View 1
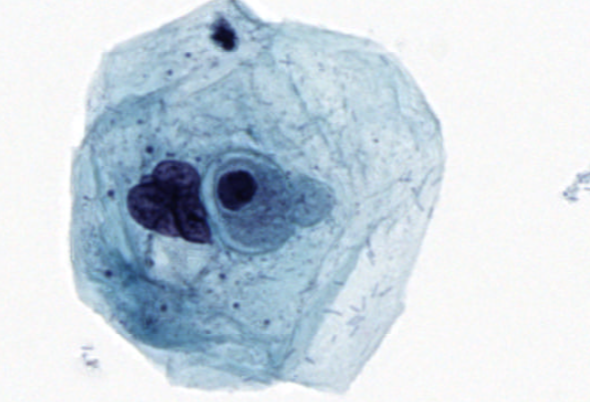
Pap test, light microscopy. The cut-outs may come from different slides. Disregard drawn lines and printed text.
{"finding": "ASC-US", "category": "epithelial cell abnormality, squamous"}
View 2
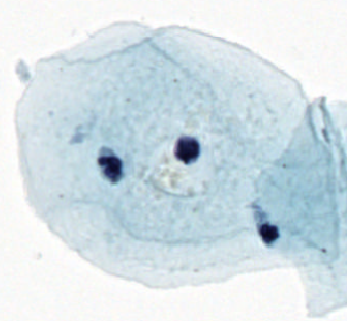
{"finding": "superficial squamous cell(s)", "category": "normal cellular component"}
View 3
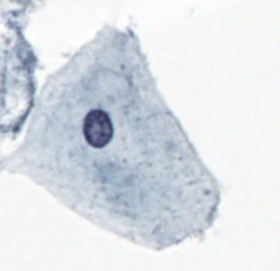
{"finding": "intermediate squamous cell(s)", "category": "normal cellular component"}
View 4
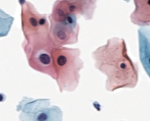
{"finding": "ASC-US", "category": "epithelial cell abnormality, squamous"}
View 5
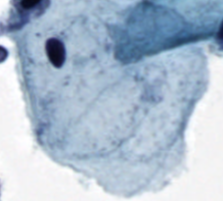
{"finding": "superficial squamous cell(s)", "category": "normal cellular component"}
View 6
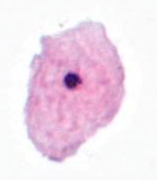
{"finding": "superficial squamous cell(s)", "category": "normal cellular component"}
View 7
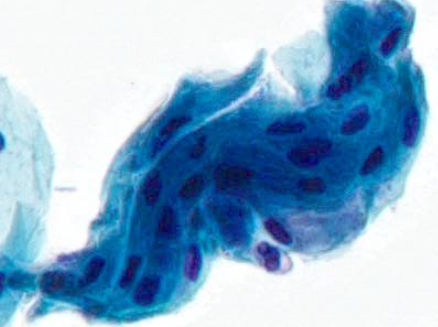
{"finding": "squamous metaplasia", "category": "non-neoplastic finding"}
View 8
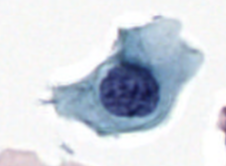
{"finding": "LSIL", "category": "epithelial cell abnormality, squamous"}